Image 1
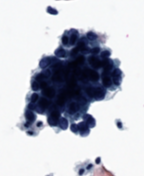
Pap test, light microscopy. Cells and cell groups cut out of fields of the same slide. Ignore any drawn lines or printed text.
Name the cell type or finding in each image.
Endometrial cells.
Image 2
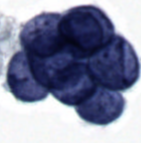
The finding here is endometrial cells.